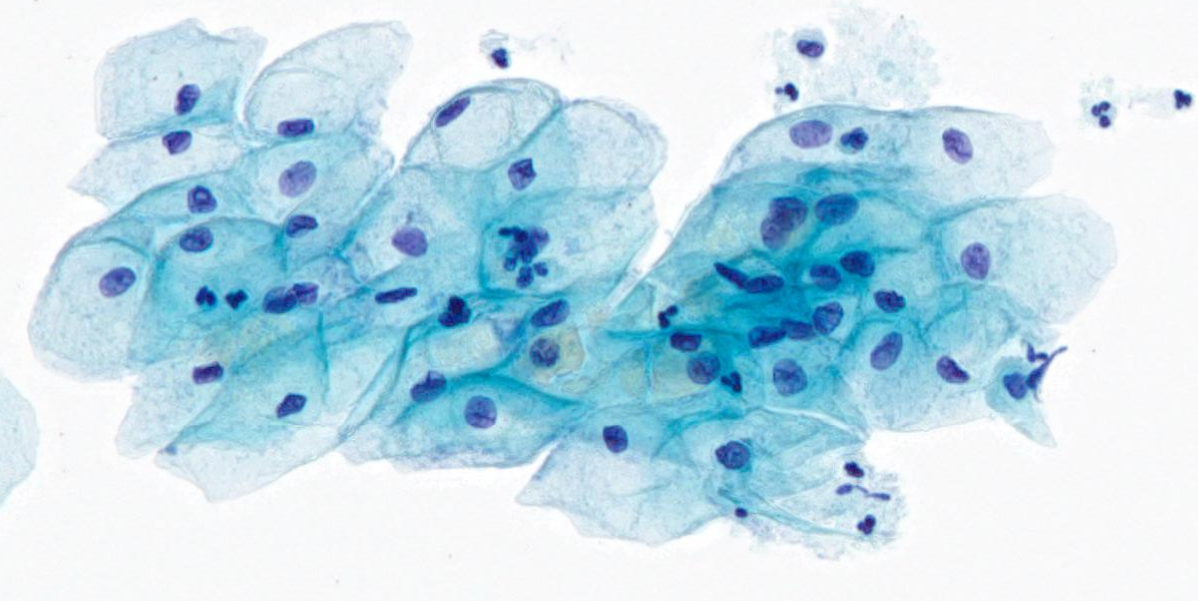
Papanicolaou-stained cervical cytology.
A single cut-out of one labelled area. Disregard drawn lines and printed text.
Read as intermediate squamous cell(s).